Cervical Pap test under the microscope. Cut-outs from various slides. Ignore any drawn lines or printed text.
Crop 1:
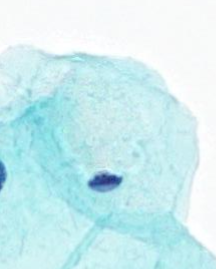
Seen here: superficial squamous cell(s) (category: normal cellular component).
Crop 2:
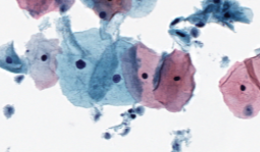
This shows Gardnerella vaginalis (shift in flora suggestive of bacterial vaginosis).